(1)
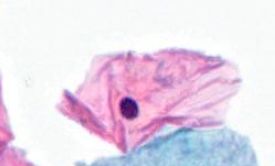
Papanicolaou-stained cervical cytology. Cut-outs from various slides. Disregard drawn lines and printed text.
{"finding": "superficial squamous cell(s)", "category": "normal cellular component"}
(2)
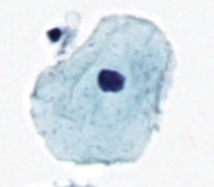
{"finding": "intermediate squamous cell(s)", "category": "normal cellular component"}
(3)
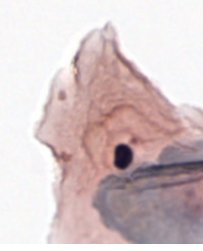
{"finding": "superficial squamous cell(s)", "category": "normal cellular component"}
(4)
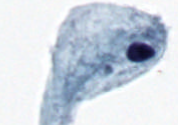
{"finding": "intermediate squamous cell(s)", "category": "normal cellular component"}
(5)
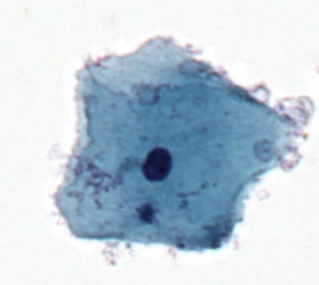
{"finding": "intermediate squamous cell(s)", "category": "normal cellular component"}